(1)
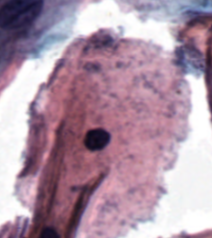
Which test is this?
Cervical Pap test under the microscope.
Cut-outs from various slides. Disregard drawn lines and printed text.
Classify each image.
The finding here is superficial squamous cell(s).
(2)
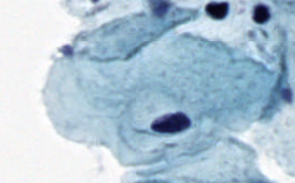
Seen here: intermediate squamous cell(s) (category: normal cellular component).
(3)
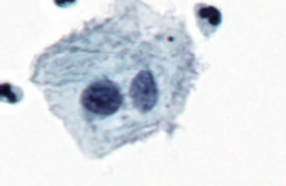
Intermediate squamous cell(s).
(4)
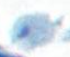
Seen here: Trichomonas vaginalis (category: organism).
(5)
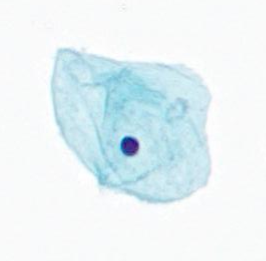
This shows superficial squamous cell(s).
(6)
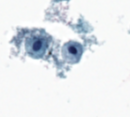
The finding here is parabasal cell(s).